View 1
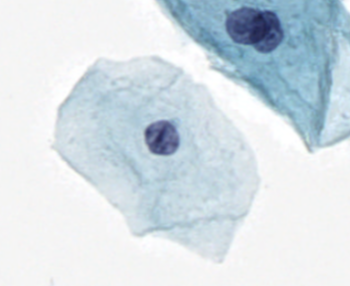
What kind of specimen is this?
Gynecologic cytology (Pap test).
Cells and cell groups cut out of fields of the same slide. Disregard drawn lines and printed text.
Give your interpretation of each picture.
This shows intermediate squamous cell(s).
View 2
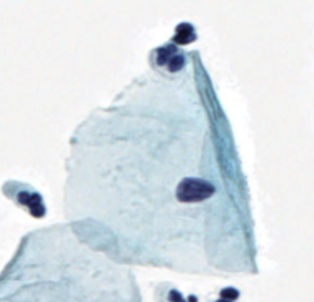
Intermediate squamous cell(s).
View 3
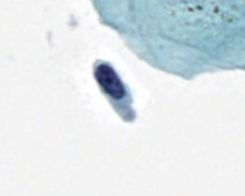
Seen here: endocervical glandular cell(s) (category: normal cellular component).
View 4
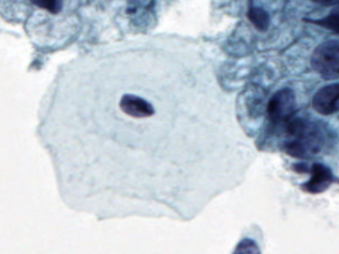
This shows superficial squamous cell(s).
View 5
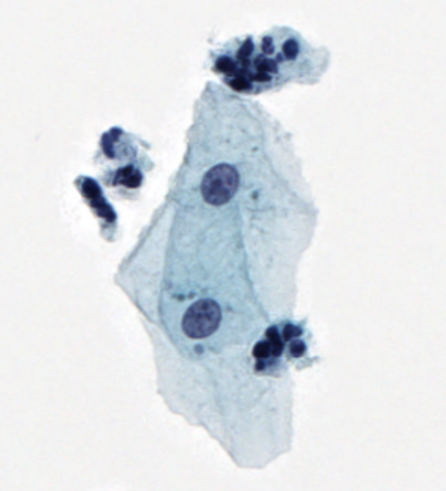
Seen here: intermediate squamous cell(s) (category: normal cellular component).
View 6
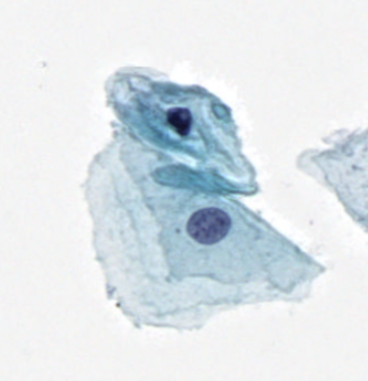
Intermediate squamous cell(s).
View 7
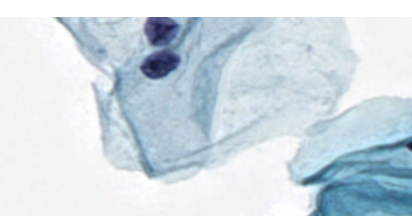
The finding here is intermediate squamous cell(s).
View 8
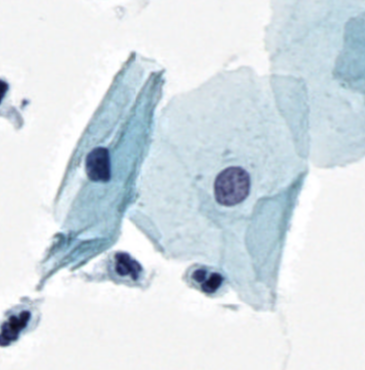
Read as intermediate squamous cell(s).